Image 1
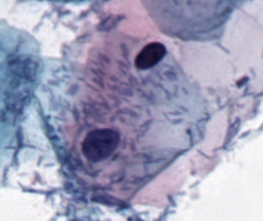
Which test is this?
Pap test, light microscopy.
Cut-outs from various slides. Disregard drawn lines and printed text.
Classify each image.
Intermediate squamous cell(s).
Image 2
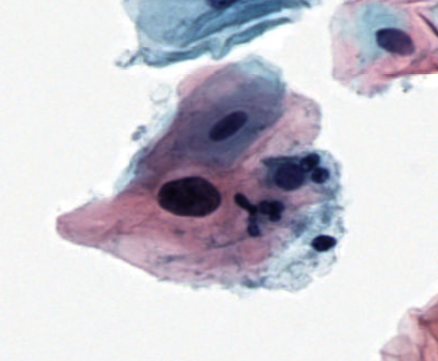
The finding here is ASC-US.
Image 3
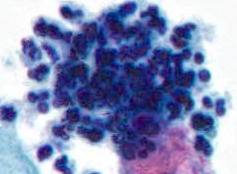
Interpretation: polymorphonuclear neutrophil(s).